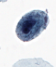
Cervical cytology, Papanicolaou stain.
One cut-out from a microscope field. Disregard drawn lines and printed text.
Atypical squamous cells of undetermined significance (ASC-US).